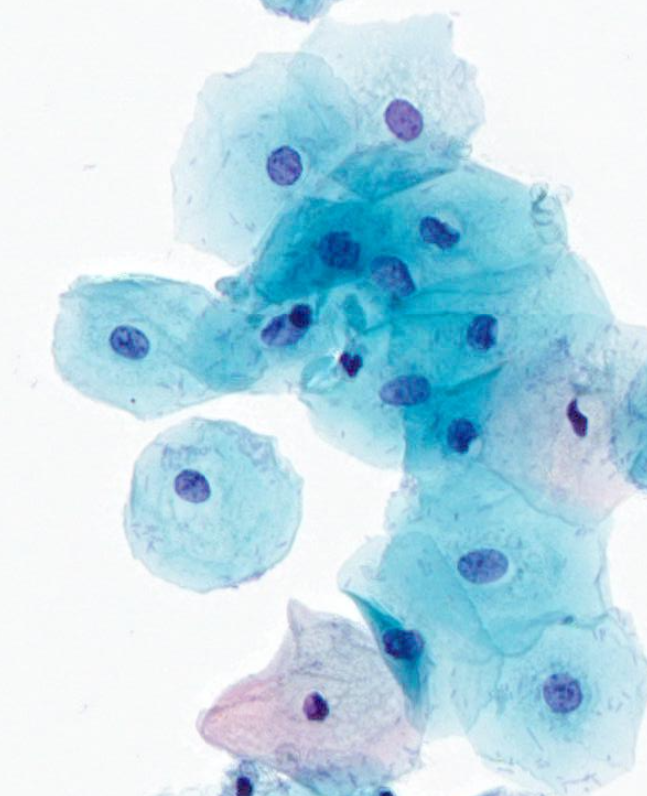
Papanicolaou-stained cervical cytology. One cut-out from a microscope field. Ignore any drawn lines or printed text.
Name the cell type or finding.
Intermediate squamous cell(s). Category: normal cellular component.